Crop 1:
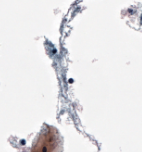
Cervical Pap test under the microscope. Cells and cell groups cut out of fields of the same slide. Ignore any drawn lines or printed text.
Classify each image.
Interpretation: Candida spp.
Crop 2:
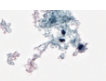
The finding here is Candida spp.